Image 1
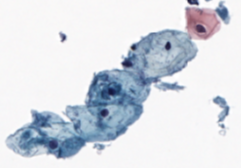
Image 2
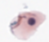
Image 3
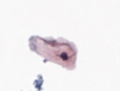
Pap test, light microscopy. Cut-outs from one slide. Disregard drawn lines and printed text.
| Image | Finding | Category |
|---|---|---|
| 1 | superficial squamous cell(s) | normal cellular component |
| 2 | keratotic change | non-neoplastic finding |
| 3 | keratotic change | non-neoplastic finding |